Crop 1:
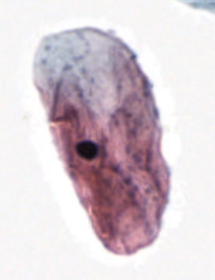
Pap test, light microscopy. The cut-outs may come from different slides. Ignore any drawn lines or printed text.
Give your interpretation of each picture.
Interpretation: superficial squamous cell(s).
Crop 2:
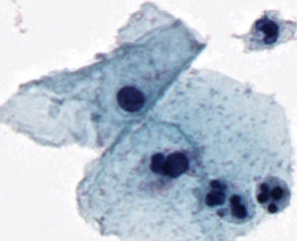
Intermediate squamous cell(s). Category: normal cellular component.
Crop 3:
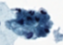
Interpretation: Gardnerella vaginalis.
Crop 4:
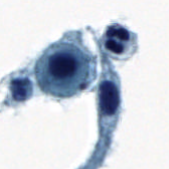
Parabasal cell(s). Category: normal cellular component.